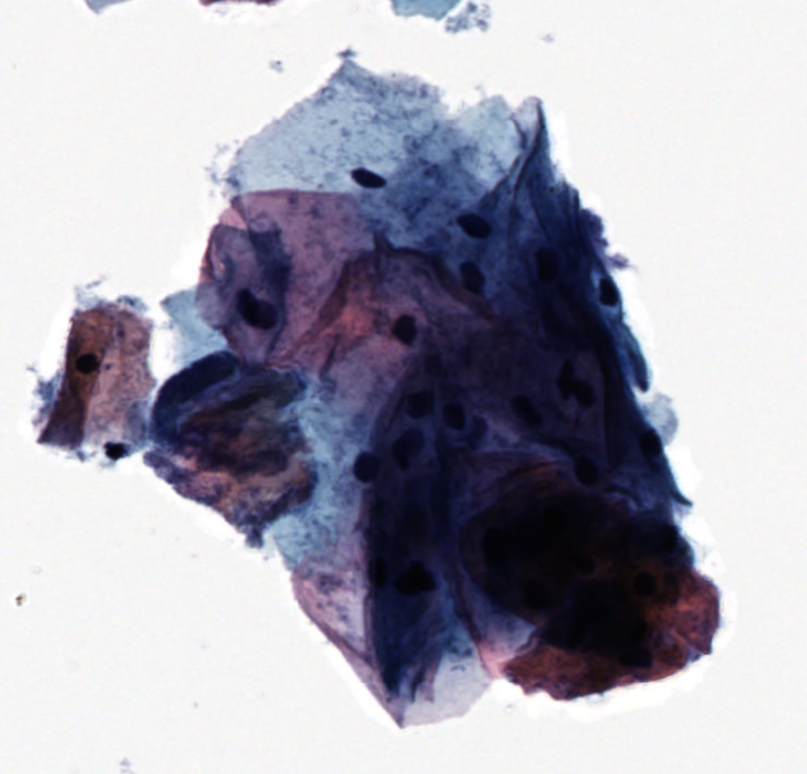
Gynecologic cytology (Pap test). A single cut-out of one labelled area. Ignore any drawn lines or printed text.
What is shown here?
Interpretation: shift in flora suggestive of bacterial vaginosis.